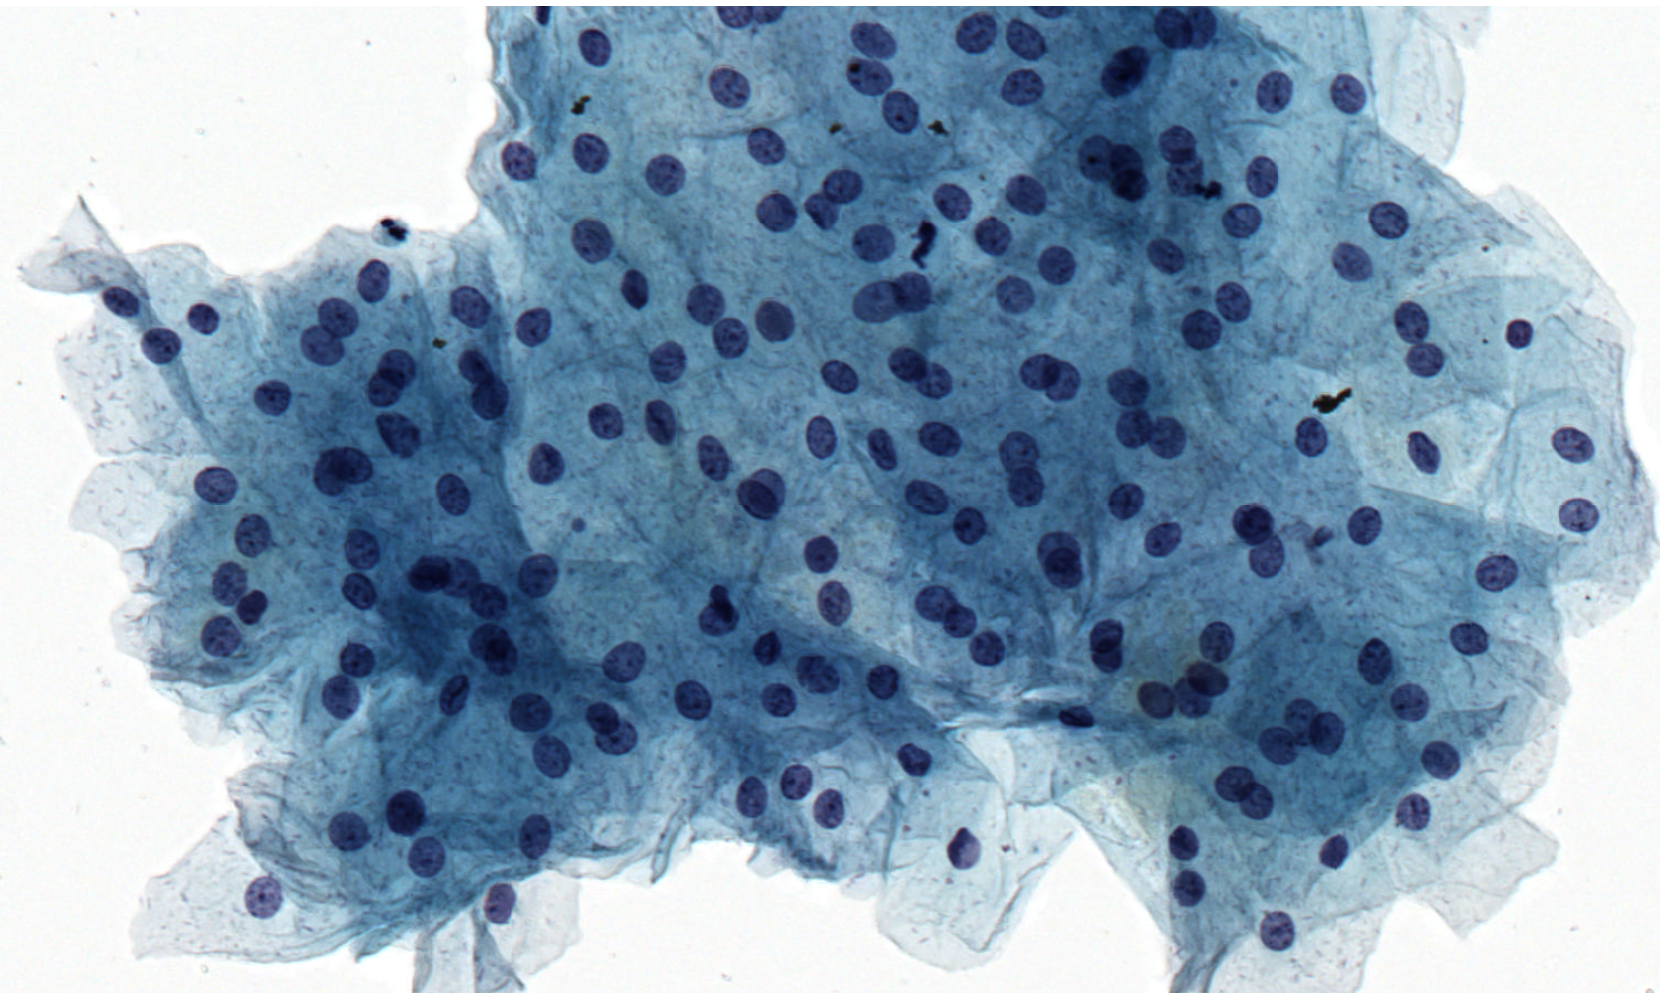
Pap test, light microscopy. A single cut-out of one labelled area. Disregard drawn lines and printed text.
Seen here: intermediate squamous cell(s) (category: normal cellular component).